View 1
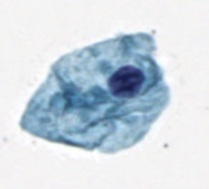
Papanicolaou-stained cervical cytology.
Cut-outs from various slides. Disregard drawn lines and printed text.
{"finding": "intermediate squamous cell(s)", "category": "normal cellular component"}
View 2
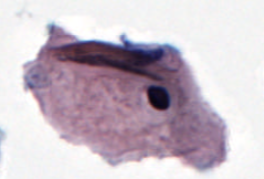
{"finding": "superficial squamous cell(s)", "category": "normal cellular component"}
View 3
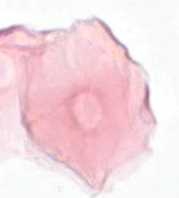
{"finding": "keratotic change", "category": "non-neoplastic finding"}
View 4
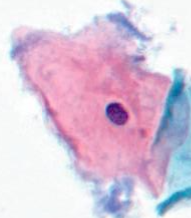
{"finding": "superficial squamous cell(s)", "category": "normal cellular component"}
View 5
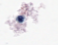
{"finding": "lymphocyte(s)"}